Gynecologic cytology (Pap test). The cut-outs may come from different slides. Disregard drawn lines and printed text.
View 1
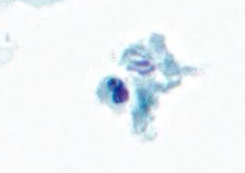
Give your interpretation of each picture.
Polymorphonuclear neutrophil(s).
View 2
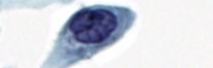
The finding here is high-grade squamous intraepithelial lesion (HSIL).
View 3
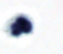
Read as polymorphonuclear neutrophil(s).
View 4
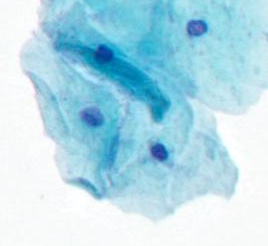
Interpretation: intermediate squamous cell(s).
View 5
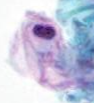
The finding here is superficial squamous cell(s).
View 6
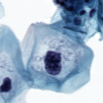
Seen here: LSIL (category: epithelial cell abnormality, squamous).